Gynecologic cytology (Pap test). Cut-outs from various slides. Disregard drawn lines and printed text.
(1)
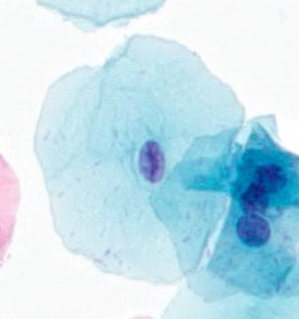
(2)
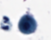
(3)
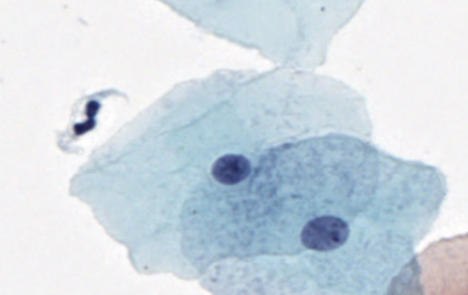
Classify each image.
Image 1: intermediate squamous cell(s)
Image 2: squamous metaplasia
Image 3: intermediate squamous cell(s)